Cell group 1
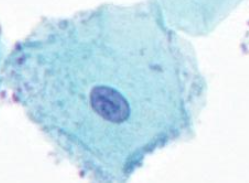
Cervical Pap test under the microscope.
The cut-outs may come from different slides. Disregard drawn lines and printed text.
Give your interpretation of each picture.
The finding here is Gardnerella vaginalis.
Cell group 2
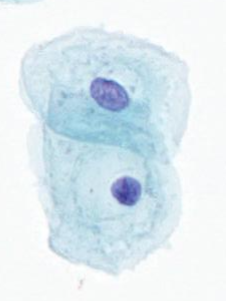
Read as intermediate squamous cell(s).
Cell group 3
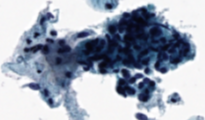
This shows endocervical cell(s).
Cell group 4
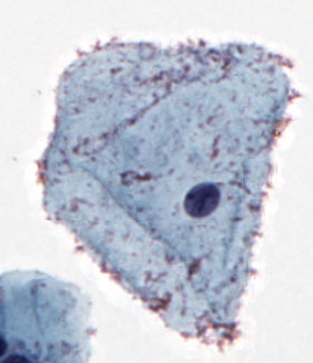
Interpretation: intermediate squamous cell(s).